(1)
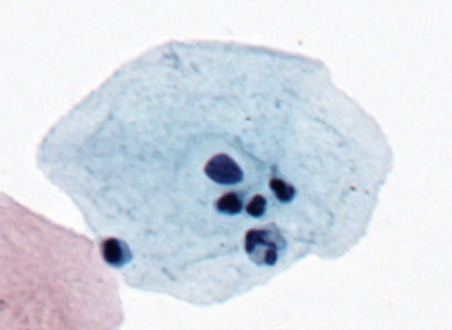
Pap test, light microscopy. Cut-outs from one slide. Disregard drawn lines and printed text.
Finding: intermediate squamous cell(s)
Category: normal cellular component
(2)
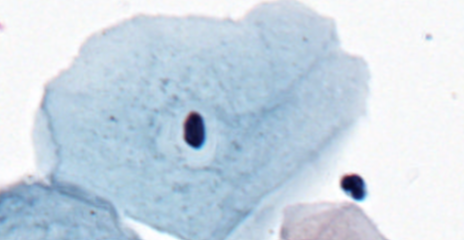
Finding: superficial squamous cell(s)
Category: normal cellular component
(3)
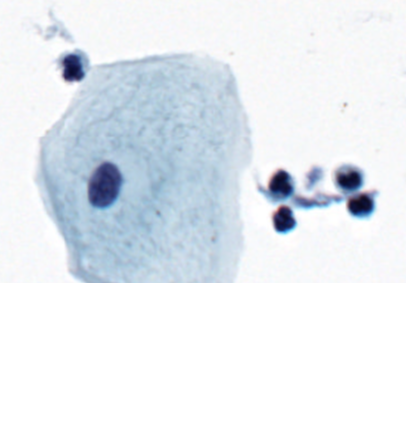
Finding: intermediate squamous cell(s)
Category: normal cellular component
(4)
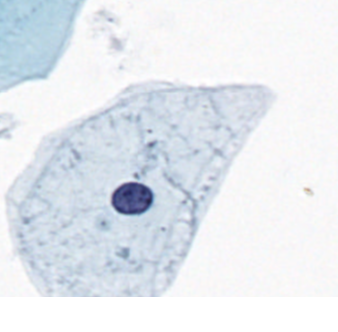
Finding: intermediate squamous cell(s)
Category: normal cellular component
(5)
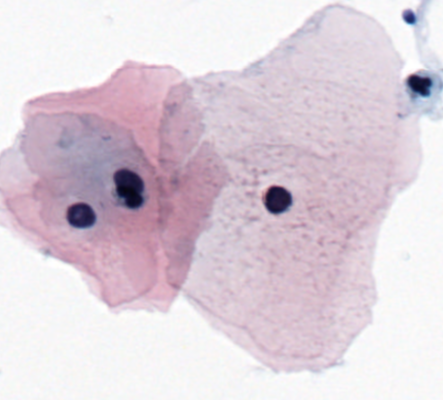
Finding: superficial squamous cell(s)
Category: normal cellular component
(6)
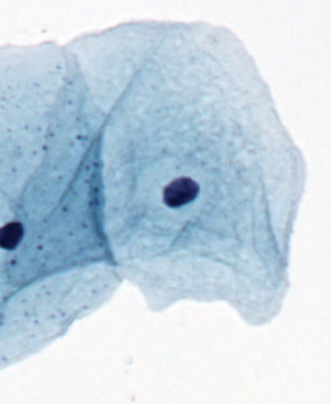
Finding: superficial squamous cell(s)
Category: normal cellular component